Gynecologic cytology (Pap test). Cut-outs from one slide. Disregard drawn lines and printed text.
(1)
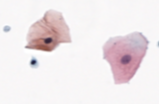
Superficial squamous cell(s). Category: normal cellular component.
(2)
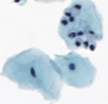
Read as intermediate squamous cell(s).
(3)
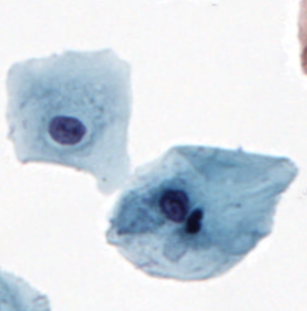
This shows intermediate squamous cell(s).
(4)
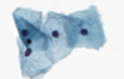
Seen here: intermediate squamous cell(s) (category: normal cellular component).